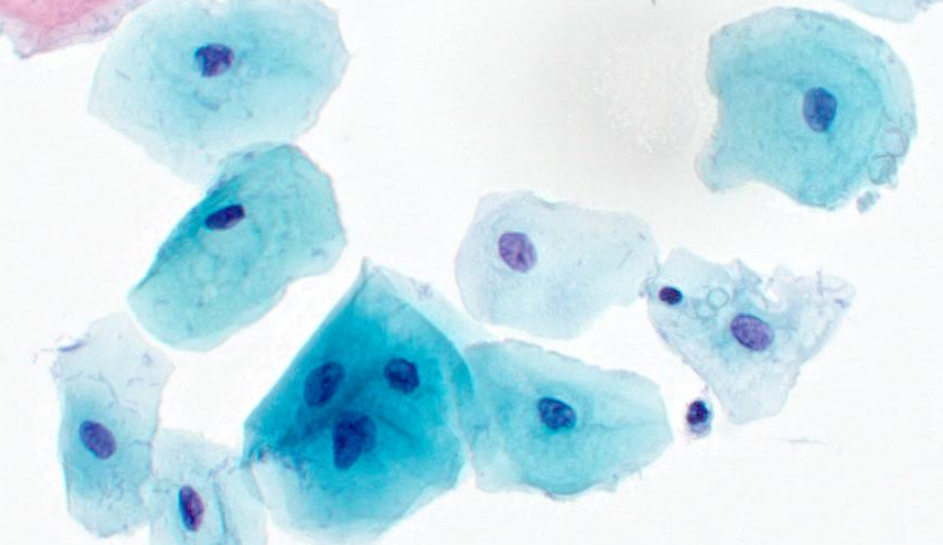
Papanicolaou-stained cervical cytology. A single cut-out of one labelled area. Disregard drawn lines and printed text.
{"finding": "intermediate squamous cell(s)", "category": "normal cellular component"}